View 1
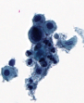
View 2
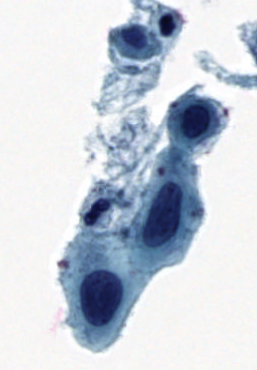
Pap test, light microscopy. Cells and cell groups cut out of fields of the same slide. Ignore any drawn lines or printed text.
View 1: high-grade squamous intraepithelial lesion (HSIL)
View 2: LSIL